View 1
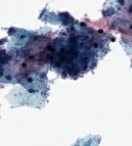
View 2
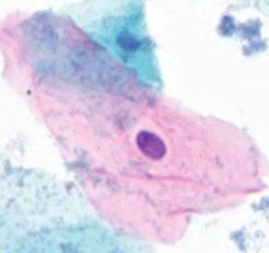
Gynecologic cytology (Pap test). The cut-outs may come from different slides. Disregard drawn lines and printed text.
{"view_1": "Gardnerella vaginalis", "view_2": "superficial squamous cell(s)"}